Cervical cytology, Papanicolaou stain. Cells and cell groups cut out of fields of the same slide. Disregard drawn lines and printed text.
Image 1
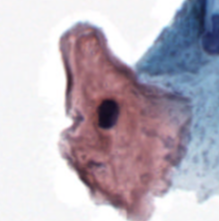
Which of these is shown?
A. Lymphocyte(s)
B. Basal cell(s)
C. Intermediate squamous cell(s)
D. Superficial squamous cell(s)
D. Superficial squamous cell(s)
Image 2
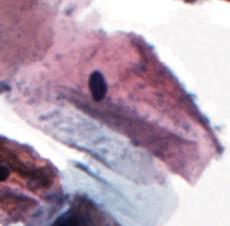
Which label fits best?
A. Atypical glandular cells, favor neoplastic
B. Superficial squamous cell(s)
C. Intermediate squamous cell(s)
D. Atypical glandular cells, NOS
B. Superficial squamous cell(s)